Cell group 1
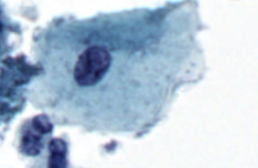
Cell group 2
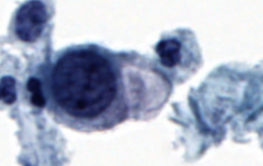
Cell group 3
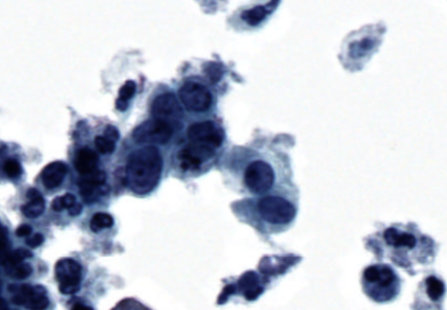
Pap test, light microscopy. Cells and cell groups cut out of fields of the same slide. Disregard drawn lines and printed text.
Cell group 1: intermediate squamous cell(s)
Cell group 2: atypical squamous cells, cannot exclude HSIL (ASC-H)
Cell group 3: atypical squamous cells, cannot exclude HSIL (ASC-H)